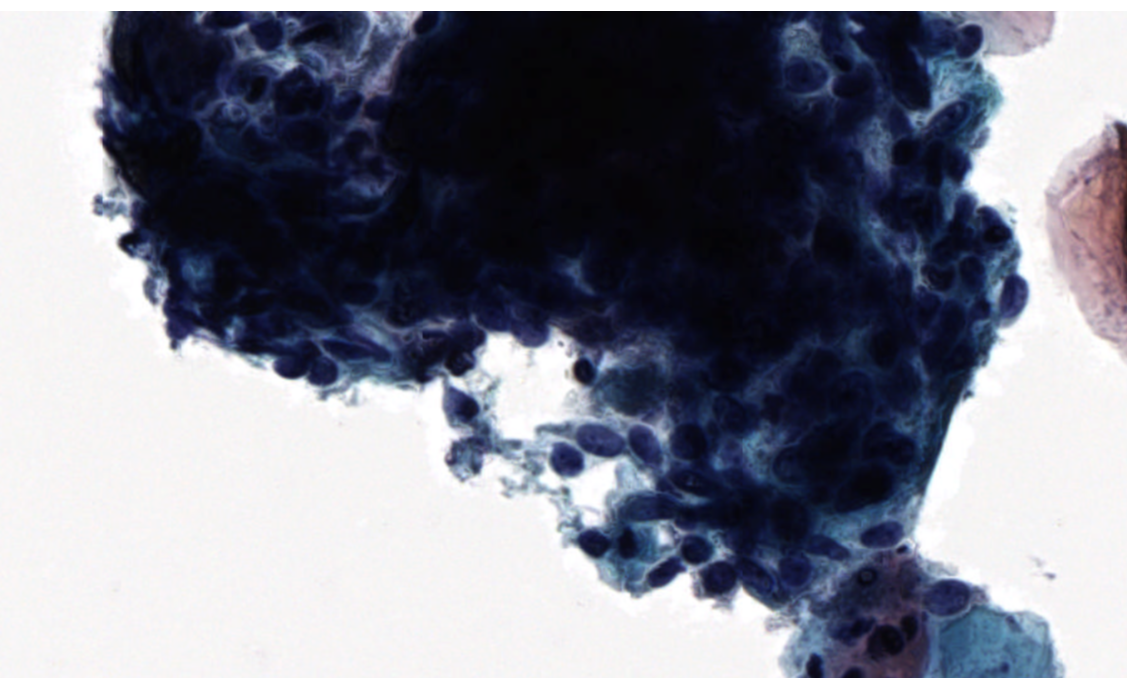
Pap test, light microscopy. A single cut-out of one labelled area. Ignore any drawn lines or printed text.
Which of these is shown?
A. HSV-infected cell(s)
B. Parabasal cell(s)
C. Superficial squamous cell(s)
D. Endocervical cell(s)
D. Endocervical cell(s)